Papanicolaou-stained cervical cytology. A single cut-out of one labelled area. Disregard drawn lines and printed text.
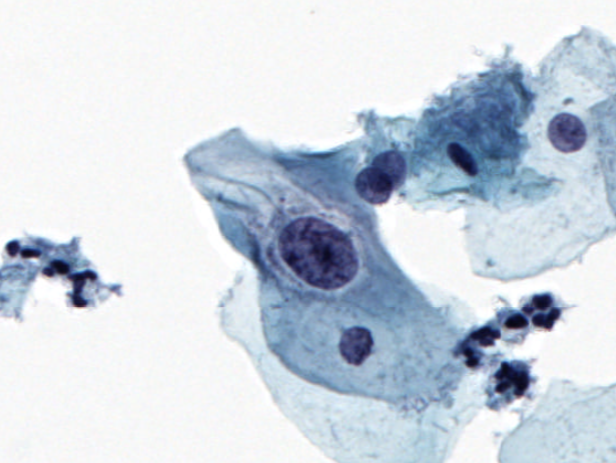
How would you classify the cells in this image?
The finding here is LSIL.